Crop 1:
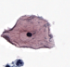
Gynecologic cytology (Pap test).
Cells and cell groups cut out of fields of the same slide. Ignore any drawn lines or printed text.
{"finding": "superficial squamous cell(s)", "category": "normal cellular component"}
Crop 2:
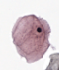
{"finding": "superficial squamous cell(s)", "category": "normal cellular component"}
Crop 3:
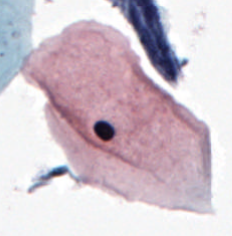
{"finding": "superficial squamous cell(s)", "category": "normal cellular component"}
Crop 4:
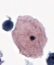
{"finding": "superficial squamous cell(s)", "category": "normal cellular component"}
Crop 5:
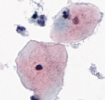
{"finding": "superficial squamous cell(s)", "category": "normal cellular component"}